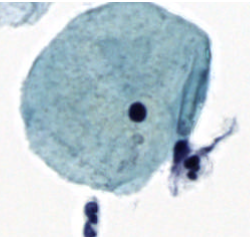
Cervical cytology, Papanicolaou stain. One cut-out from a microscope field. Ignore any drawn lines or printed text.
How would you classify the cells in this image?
This shows superficial squamous cell(s).